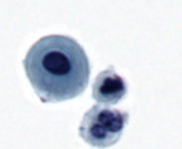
Papanicolaou-stained cervical cytology.
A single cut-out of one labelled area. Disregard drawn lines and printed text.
Finding: squamous metaplasia
Category: non-neoplastic finding